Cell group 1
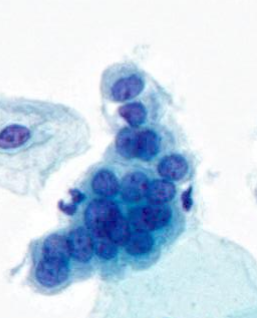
Papanicolaou-stained cervical cytology.
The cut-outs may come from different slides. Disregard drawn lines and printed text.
The finding here is endocervical cell(s).
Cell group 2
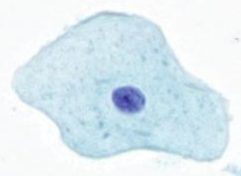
Read as intermediate squamous cell(s).
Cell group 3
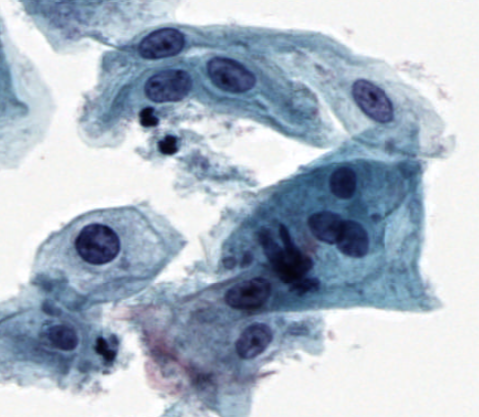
Squamous metaplasia. Category: non-neoplastic finding.
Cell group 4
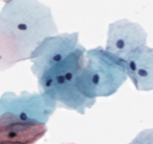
Intermediate squamous cell(s). Category: normal cellular component.
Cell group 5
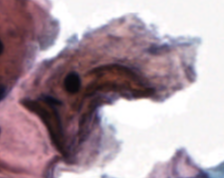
Seen here: superficial squamous cell(s) (category: normal cellular component).